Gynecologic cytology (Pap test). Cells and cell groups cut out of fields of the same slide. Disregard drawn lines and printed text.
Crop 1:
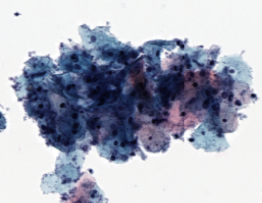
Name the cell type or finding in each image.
Interpretation: Gardnerella vaginalis (shift in flora suggestive of bacterial vaginosis).
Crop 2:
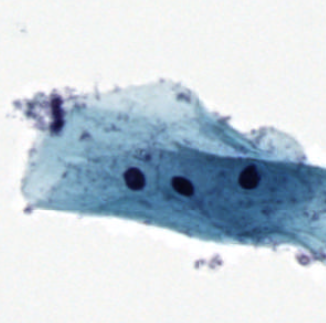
The finding here is Gardnerella vaginalis (shift in flora suggestive of bacterial vaginosis).